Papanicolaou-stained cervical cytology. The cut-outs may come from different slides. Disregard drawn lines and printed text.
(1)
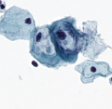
LSIL. Category: epithelial cell abnormality, squamous.
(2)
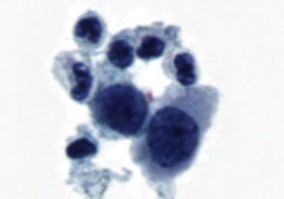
Seen here: high-grade squamous intraepithelial lesion (HSIL) (category: epithelial cell abnormality, squamous).
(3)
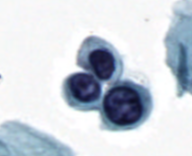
High-grade squamous intraepithelial lesion (HSIL). Category: epithelial cell abnormality, squamous.